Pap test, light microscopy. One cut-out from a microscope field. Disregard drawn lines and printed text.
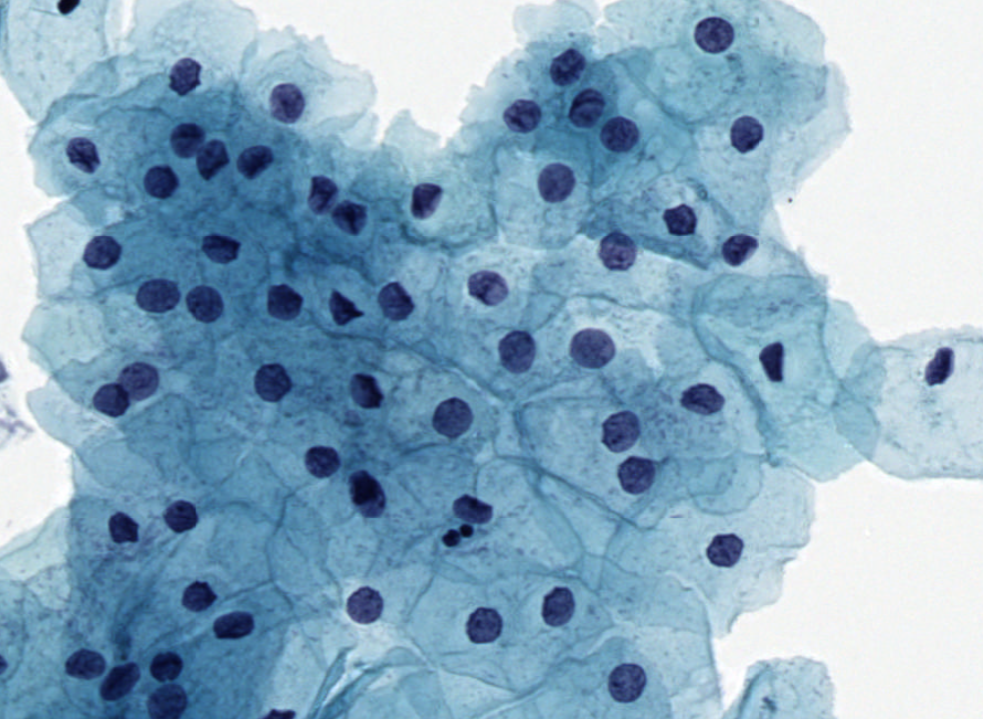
This shows intermediate squamous cell(s).